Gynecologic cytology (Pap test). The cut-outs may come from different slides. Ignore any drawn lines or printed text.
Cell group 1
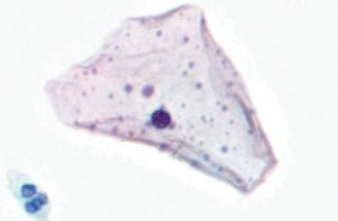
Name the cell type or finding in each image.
Superficial squamous cell(s).
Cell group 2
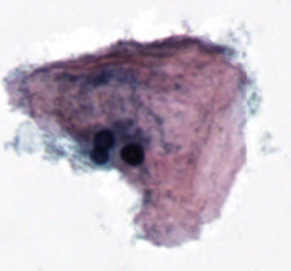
Read as superficial squamous cell(s).